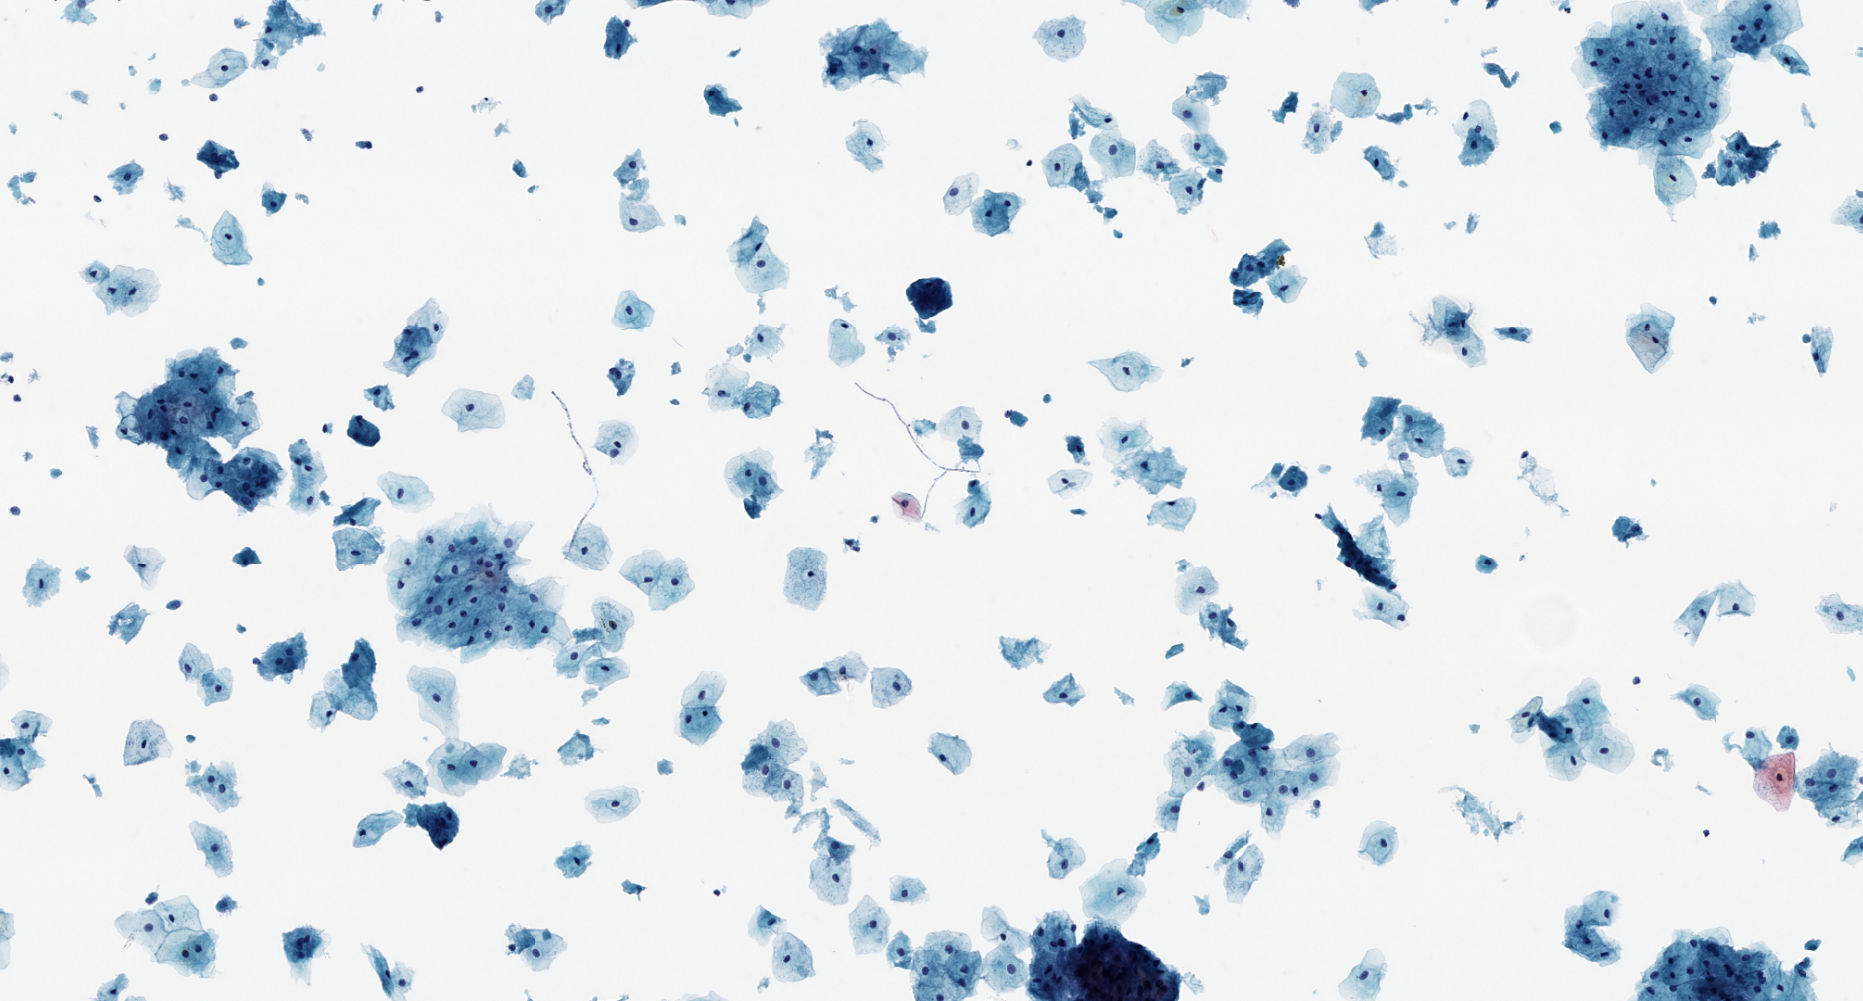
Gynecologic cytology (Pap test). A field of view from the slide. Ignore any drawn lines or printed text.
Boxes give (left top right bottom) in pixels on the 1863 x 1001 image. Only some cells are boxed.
- (532 339 613 574): Candida spp.
- (668 664 751 756): superficial squamous cell(s)
- (843 361 1006 531): Candida spp.
- (1736 737 1806 822): superficial squamous cell(s)